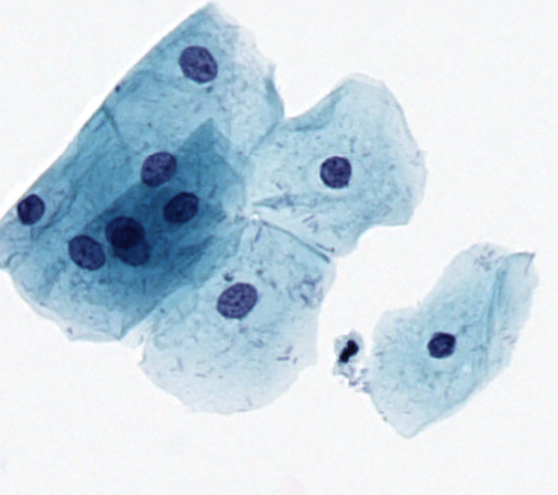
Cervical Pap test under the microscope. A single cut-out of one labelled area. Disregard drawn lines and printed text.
Read as intermediate squamous cell(s).